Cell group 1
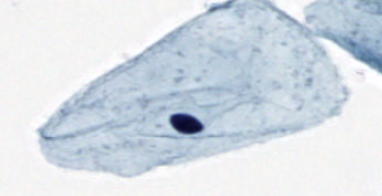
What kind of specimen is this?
Cervical cytology, Papanicolaou stain.
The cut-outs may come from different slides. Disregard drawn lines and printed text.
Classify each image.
Superficial squamous cell(s). Category: normal cellular component.
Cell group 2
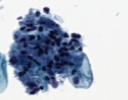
Interpretation: polymorphonuclear neutrophil(s).
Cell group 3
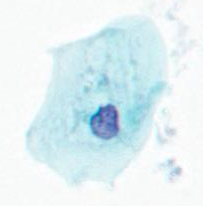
Intermediate squamous cell(s).
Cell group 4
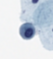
This shows parabasal cell(s).
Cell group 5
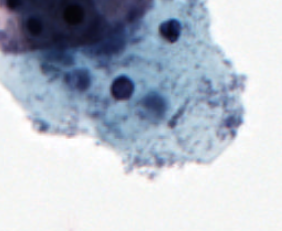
The finding here is Gardnerella vaginalis (shift in flora suggestive of bacterial vaginosis).
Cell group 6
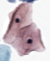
Superficial squamous cell(s). Category: normal cellular component.